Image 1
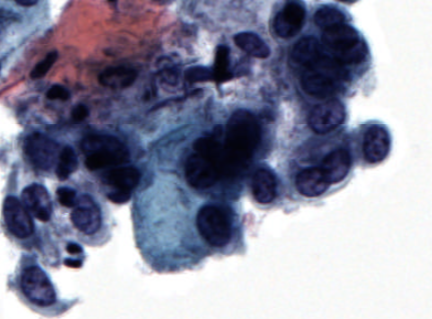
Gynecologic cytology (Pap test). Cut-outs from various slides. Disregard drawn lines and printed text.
Interpretation: HSIL.
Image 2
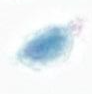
Trichomonas vaginalis.
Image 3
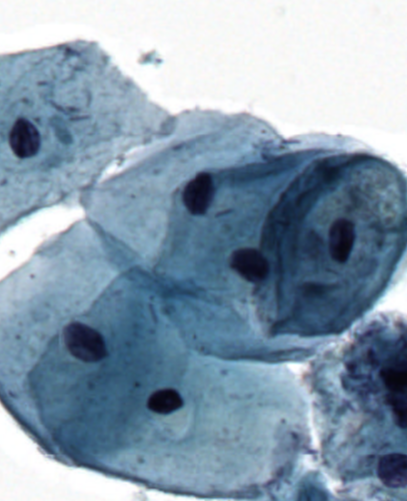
The finding here is superficial squamous cell(s).
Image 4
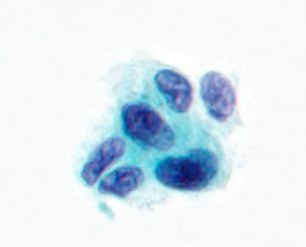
Interpretation: HSIL.